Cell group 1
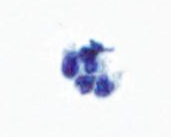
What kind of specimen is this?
Pap test, light microscopy.
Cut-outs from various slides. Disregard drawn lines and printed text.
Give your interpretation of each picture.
Interpretation: neutrophil(s).
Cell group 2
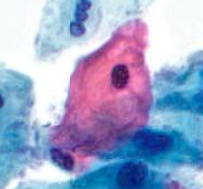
This shows superficial squamous cell(s).
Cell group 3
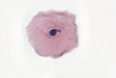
Read as superficial squamous cell(s).
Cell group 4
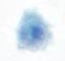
The finding here is Trichomonas vaginalis.
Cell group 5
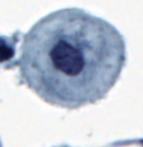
Seen here: parabasal cell(s) (category: normal cellular component).
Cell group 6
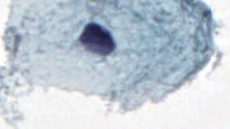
Interpretation: intermediate squamous cell(s).
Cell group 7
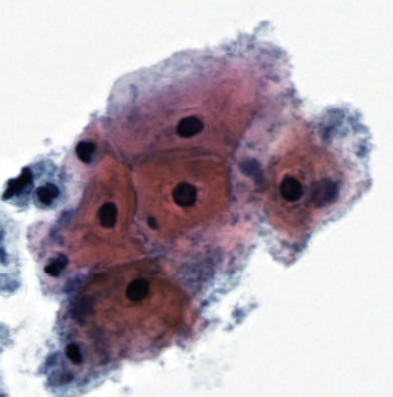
The finding here is shift in flora suggestive of bacterial vaginosis.
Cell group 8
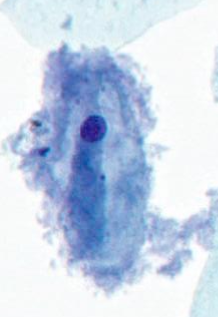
Seen here: shift in flora suggestive of bacterial vaginosis (category: organism).